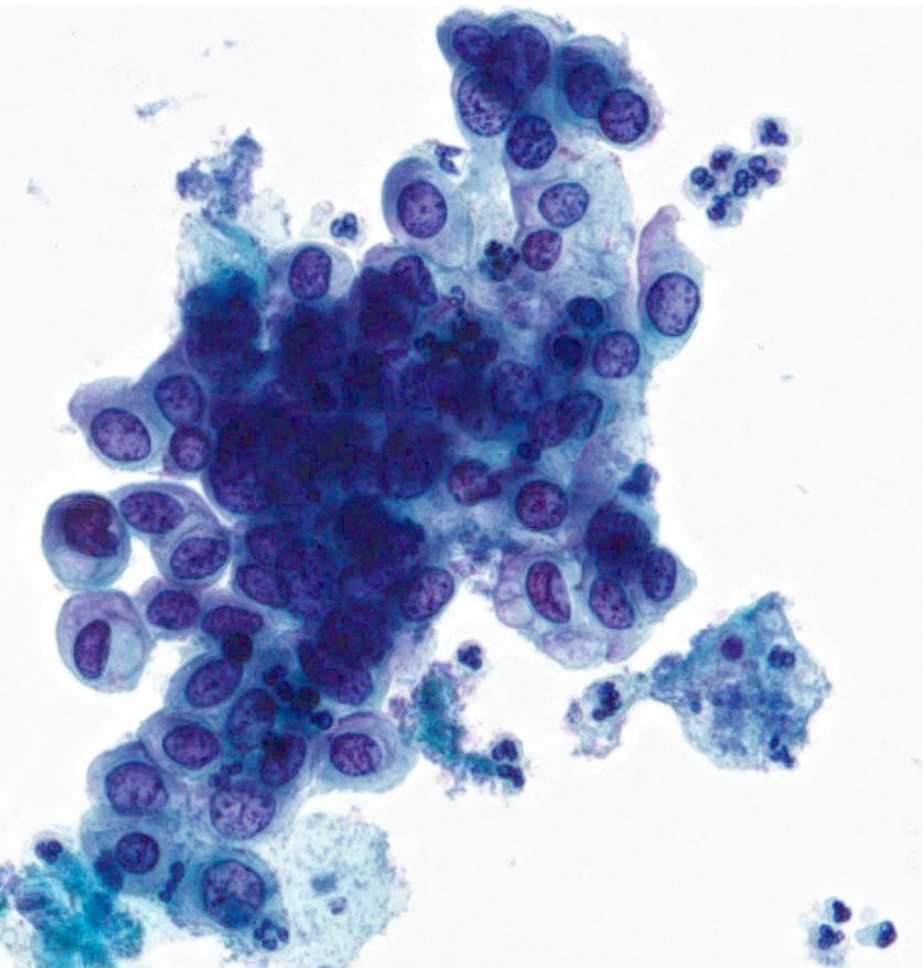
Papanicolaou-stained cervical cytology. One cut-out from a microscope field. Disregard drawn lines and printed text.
The finding here is high-grade squamous intraepithelial lesion (HSIL).